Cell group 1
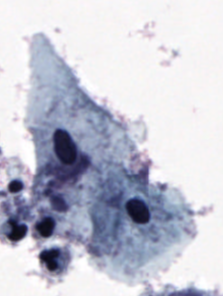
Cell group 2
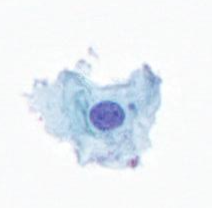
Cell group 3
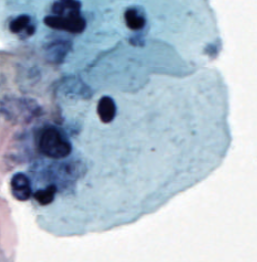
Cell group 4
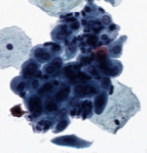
Cervical Pap test under the microscope.
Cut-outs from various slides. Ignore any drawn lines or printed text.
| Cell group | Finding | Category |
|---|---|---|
| 1 | superficial squamous cell(s) | normal cellular component |
| 2 | intermediate squamous cell(s) | normal cellular component |
| 3 | superficial squamous cell(s) | normal cellular component |
| 4 | high-grade squamous intraepithelial lesion (HSIL) | epithelial cell abnormality, squamous |